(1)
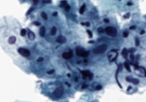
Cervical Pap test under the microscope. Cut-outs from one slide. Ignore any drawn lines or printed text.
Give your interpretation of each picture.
This shows high-grade squamous intraepithelial lesion (HSIL).
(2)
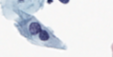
The finding here is ASC-US.
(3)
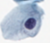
Interpretation: LSIL.
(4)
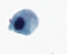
Seen here: atypical squamous cells, cannot exclude HSIL (ASC-H) (category: epithelial cell abnormality, squamous).
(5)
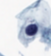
Seen here: LSIL (category: epithelial cell abnormality, squamous).
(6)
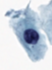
Read as LSIL.
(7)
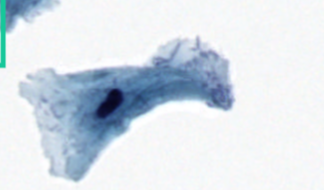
The finding here is intermediate squamous cell(s).
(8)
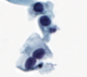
Interpretation: atypical squamous cells, cannot exclude HSIL (ASC-H).